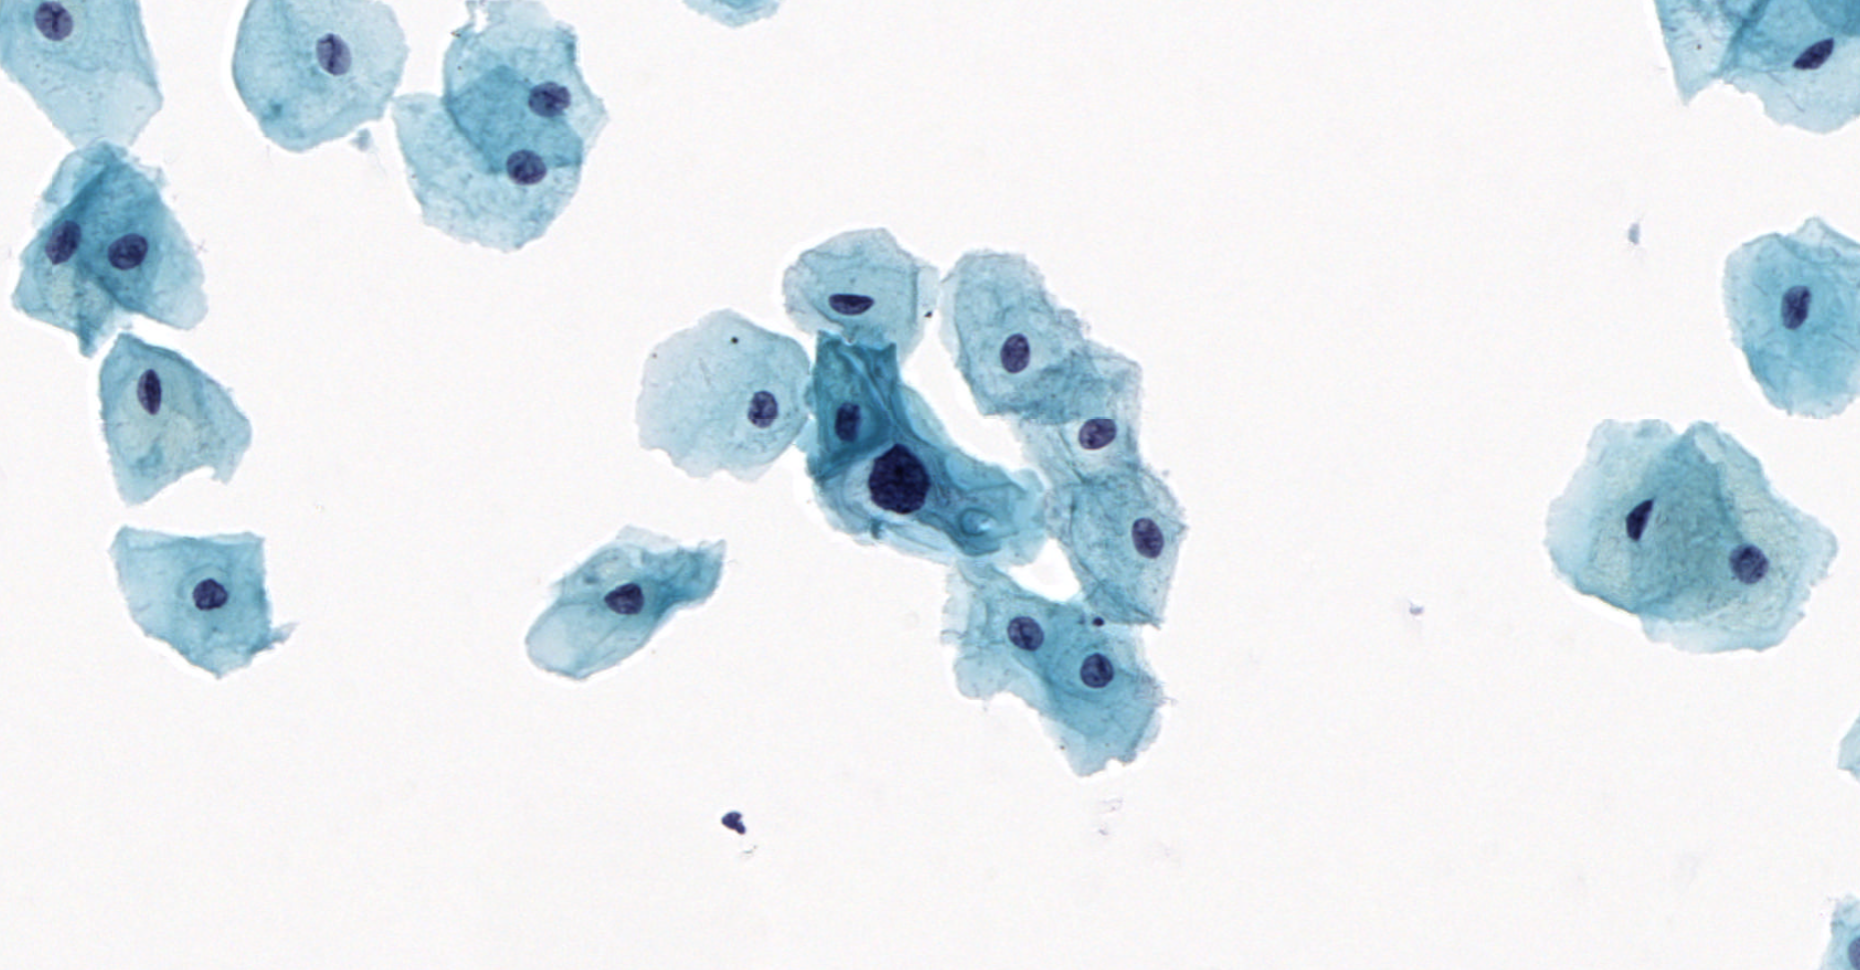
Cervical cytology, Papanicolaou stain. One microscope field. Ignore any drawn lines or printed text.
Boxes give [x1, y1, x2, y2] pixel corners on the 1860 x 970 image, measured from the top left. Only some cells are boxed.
- [20, 110, 207, 379]: intermediate squamous cell(s)
- [74, 519, 354, 687]: intermediate squamous cell(s)
- [382, 0, 627, 241]: intermediate squamous cell(s)
- [426, 493, 734, 702]: intermediate squamous cell(s)
- [752, 318, 1042, 591]: low-grade squamous intraepithelial lesion (LSIL)
- [977, 580, 1248, 816]: intermediate squamous cell(s)
- [1475, 366, 1860, 733]: intermediate squamous cell(s)